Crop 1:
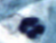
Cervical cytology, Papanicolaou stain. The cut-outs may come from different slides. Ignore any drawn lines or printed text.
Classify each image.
Read as neutrophil(s).
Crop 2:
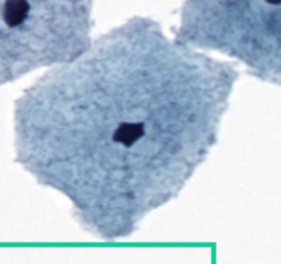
Read as Gardnerella vaginalis (shift in flora suggestive of bacterial vaginosis).
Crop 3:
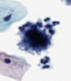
Seen here: Actinomyces spp. (category: organism).